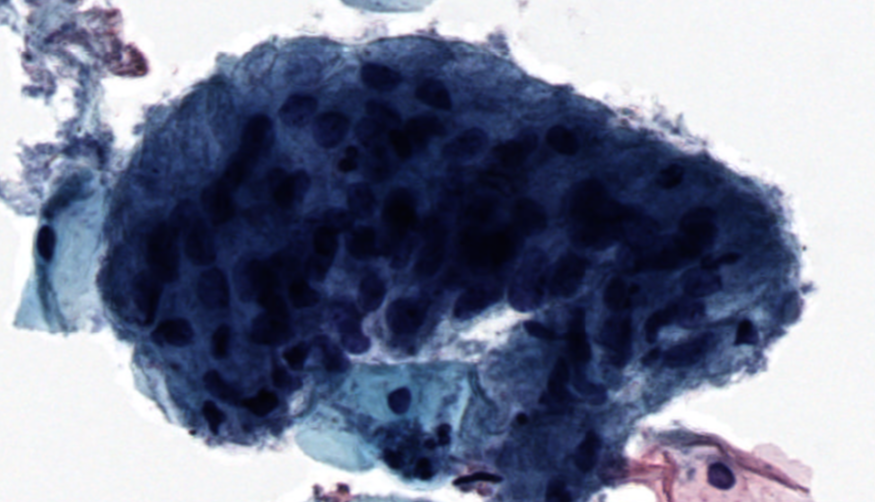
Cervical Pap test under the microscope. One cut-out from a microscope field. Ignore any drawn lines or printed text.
Endocervical glandular cell(s).